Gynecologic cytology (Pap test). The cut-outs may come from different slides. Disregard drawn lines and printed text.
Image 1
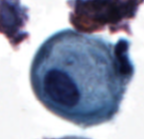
Atypical squamous cells of undetermined significance (ASC-US). Category: epithelial cell abnormality, squamous.
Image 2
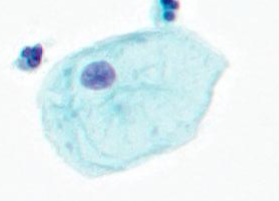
Seen here: intermediate squamous cell(s) (category: normal cellular component).
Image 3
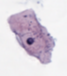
Seen here: superficial squamous cell(s) (category: normal cellular component).